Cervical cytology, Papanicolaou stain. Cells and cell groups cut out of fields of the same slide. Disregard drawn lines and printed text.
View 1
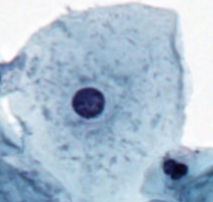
Interpretation: intermediate squamous cell(s).
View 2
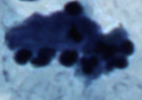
The finding here is polymorphonuclear neutrophil(s).
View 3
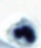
Polymorphonuclear neutrophil(s).